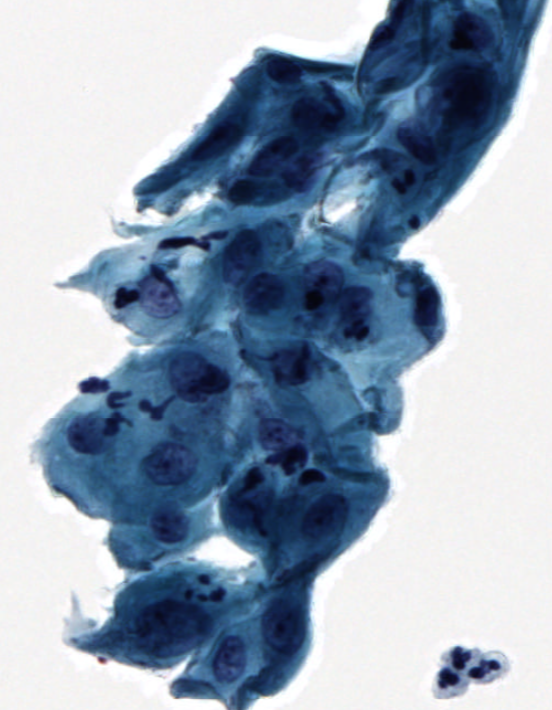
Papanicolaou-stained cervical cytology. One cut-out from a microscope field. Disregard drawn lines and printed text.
Squamous cell(s) with repair. Category: non-neoplastic finding.